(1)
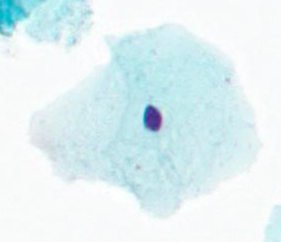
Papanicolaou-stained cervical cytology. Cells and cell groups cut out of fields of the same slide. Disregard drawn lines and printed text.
Superficial squamous cell(s).
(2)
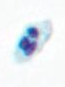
Interpretation: neutrophil(s).
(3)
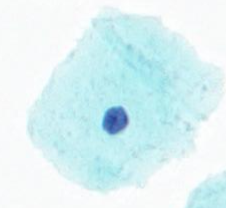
Seen here: superficial squamous cell(s) (category: normal cellular component).
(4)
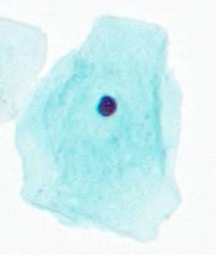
This shows superficial squamous cell(s).
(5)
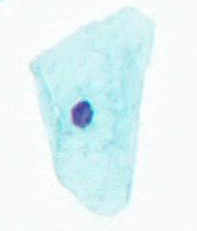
This shows superficial squamous cell(s).